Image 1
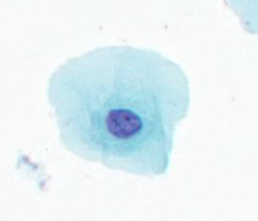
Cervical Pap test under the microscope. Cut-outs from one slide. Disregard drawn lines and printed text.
Intermediate squamous cell(s).
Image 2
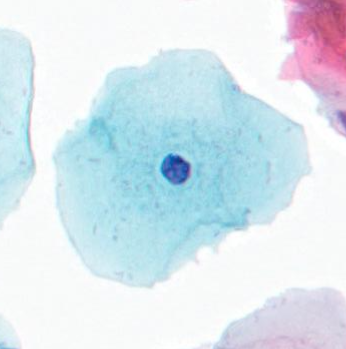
Interpretation: intermediate squamous cell(s).
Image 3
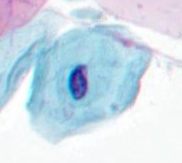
Seen here: intermediate squamous cell(s) (category: normal cellular component).
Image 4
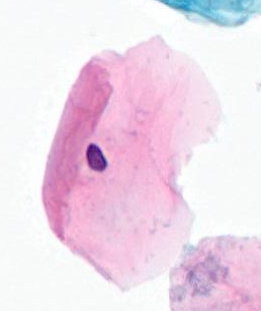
Read as superficial squamous cell(s).
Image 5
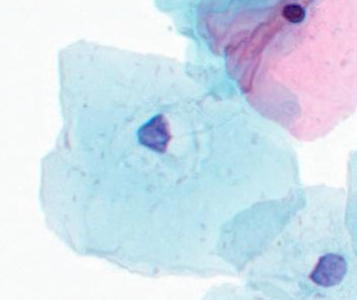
Intermediate squamous cell(s).
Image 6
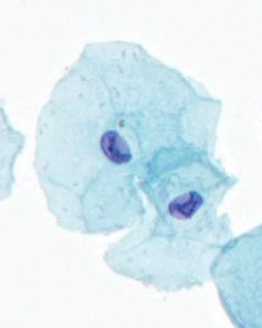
This shows intermediate squamous cell(s).
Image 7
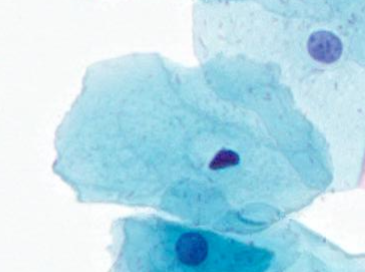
The finding here is intermediate squamous cell(s).
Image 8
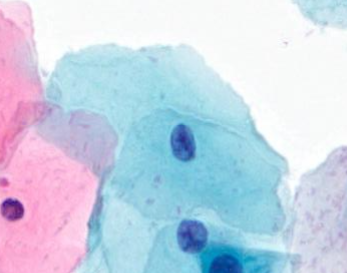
Interpretation: intermediate squamous cell(s).